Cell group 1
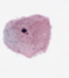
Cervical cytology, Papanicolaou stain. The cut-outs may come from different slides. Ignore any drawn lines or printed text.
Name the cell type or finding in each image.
The finding here is superficial squamous cell(s).
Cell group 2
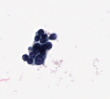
Atypical glandular cells, not otherwise specified (AGC-NOS). Category: epithelial cell abnormality, glandular.
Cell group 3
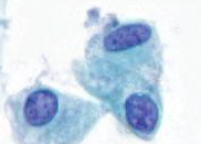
ASC-H.
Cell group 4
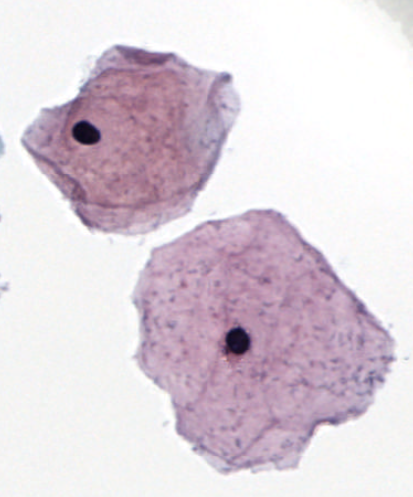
Seen here: superficial squamous cell(s) (category: normal cellular component).
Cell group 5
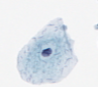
Read as intermediate squamous cell(s).
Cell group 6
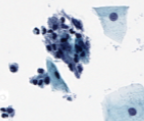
Interpretation: neutrophil(s).
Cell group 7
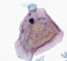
Superficial squamous cell(s).
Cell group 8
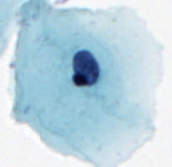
Intermediate squamous cell(s). Category: normal cellular component.